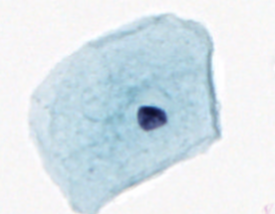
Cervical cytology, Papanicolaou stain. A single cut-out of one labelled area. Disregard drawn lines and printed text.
Read as intermediate squamous cell(s).